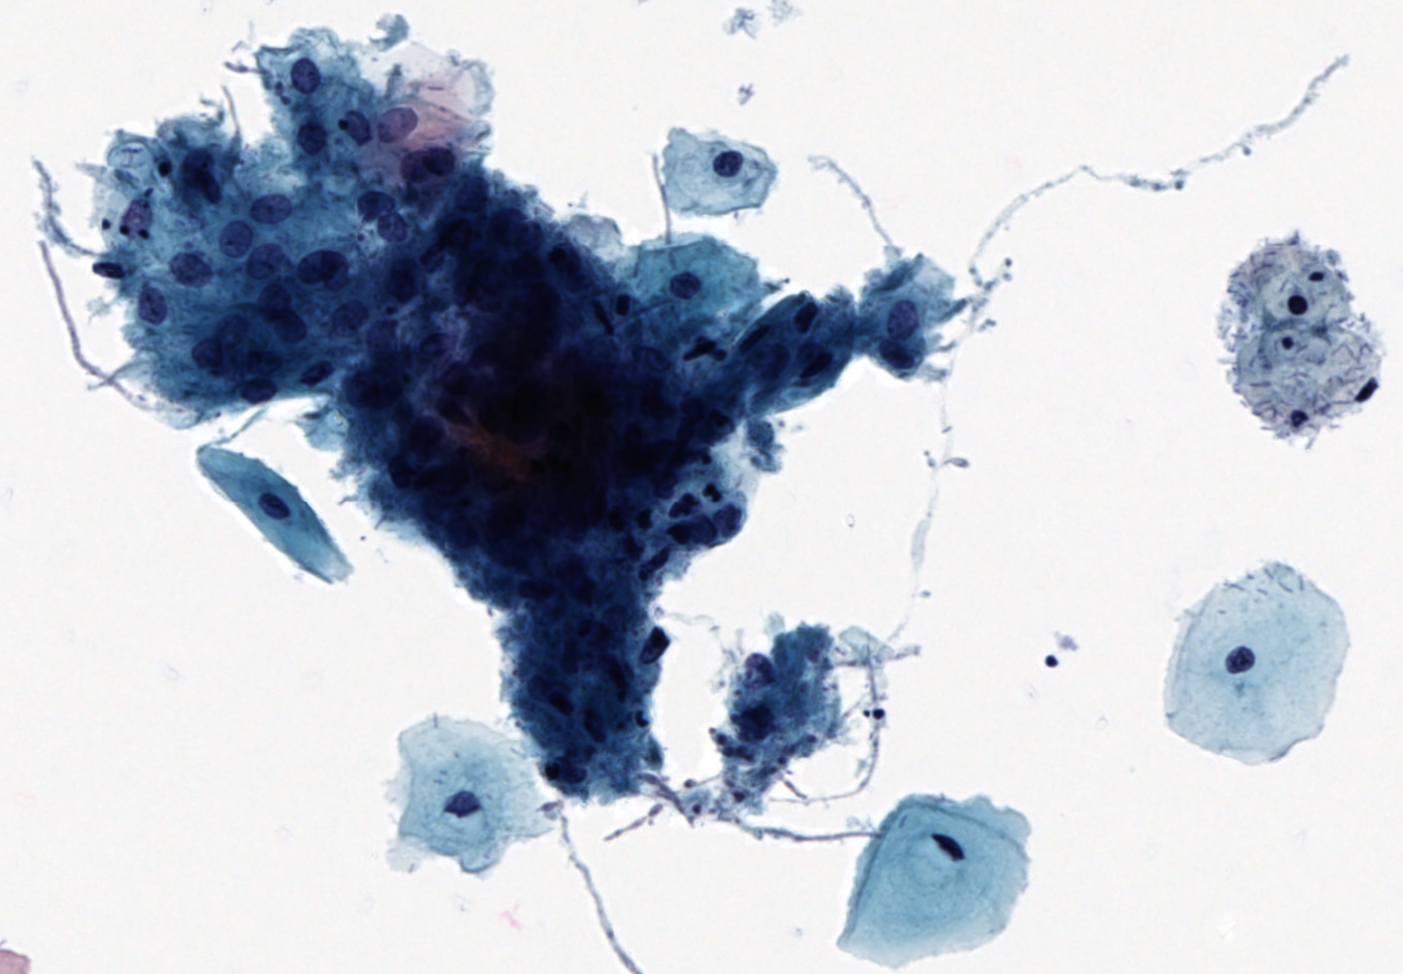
Papanicolaou-stained cervical cytology.
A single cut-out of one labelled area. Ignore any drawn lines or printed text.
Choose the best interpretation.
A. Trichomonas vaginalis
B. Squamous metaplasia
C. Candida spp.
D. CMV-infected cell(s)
C. Candida spp.